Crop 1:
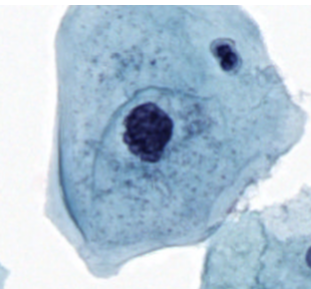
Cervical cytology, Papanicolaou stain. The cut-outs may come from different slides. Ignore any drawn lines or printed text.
Finding: LSIL
Category: epithelial cell abnormality, squamous
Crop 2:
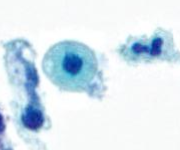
Finding: squamous metaplasia
Category: non-neoplastic finding
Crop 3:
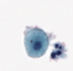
Finding: parabasal cell(s)
Category: normal cellular component
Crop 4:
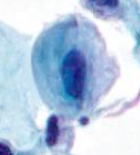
Finding: ASC-H
Category: epithelial cell abnormality, squamous
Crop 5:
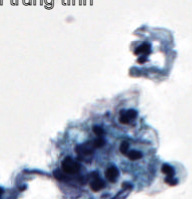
Finding: polymorphonuclear neutrophil(s)